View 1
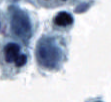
Cervical cytology, Papanicolaou stain.
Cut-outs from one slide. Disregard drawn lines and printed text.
Interpretation: Trichomonas vaginalis.
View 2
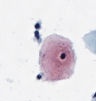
Squamous cell(s) with a perinuclear halo.
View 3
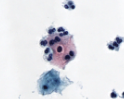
Read as squamous cell(s) with a perinuclear halo.